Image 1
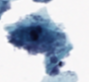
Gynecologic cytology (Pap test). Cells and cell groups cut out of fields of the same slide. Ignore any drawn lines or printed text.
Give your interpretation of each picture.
Interpretation: Gardnerella vaginalis (shift in flora suggestive of bacterial vaginosis).
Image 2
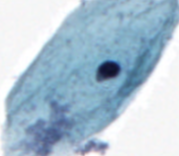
The finding here is superficial squamous cell(s).
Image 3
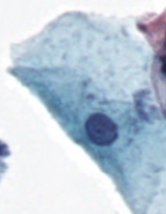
Seen here: intermediate squamous cell(s) (category: normal cellular component).
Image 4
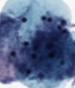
Gardnerella vaginalis (shift in flora suggestive of bacterial vaginosis).
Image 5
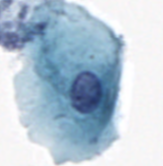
Read as intermediate squamous cell(s).
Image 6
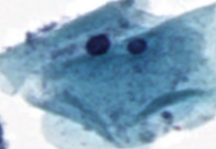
Superficial squamous cell(s). Category: normal cellular component.
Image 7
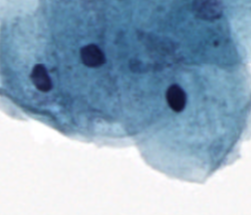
The finding here is superficial squamous cell(s).
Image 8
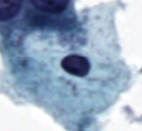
Seen here: superficial squamous cell(s) (category: normal cellular component).